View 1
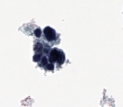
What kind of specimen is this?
Pap test, light microscopy.
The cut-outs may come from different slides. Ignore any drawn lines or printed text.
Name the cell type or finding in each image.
HSIL. Category: epithelial cell abnormality, squamous.
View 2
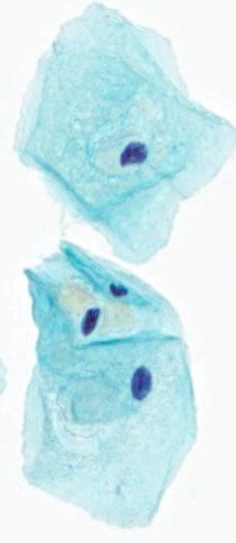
The finding here is intermediate squamous cell(s).